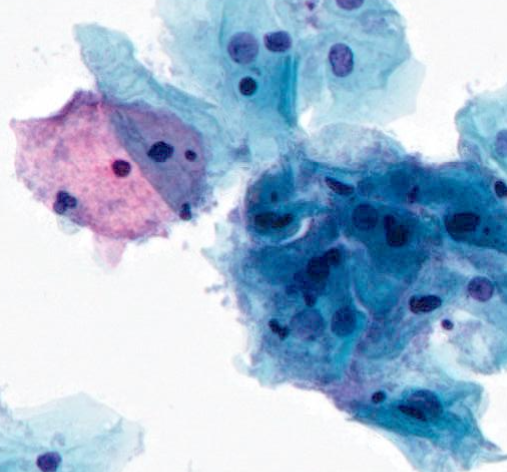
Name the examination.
Papanicolaou-stained cervical cytology.
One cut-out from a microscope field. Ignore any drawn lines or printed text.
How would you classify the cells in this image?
This shows Gardnerella vaginalis.